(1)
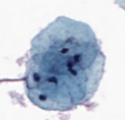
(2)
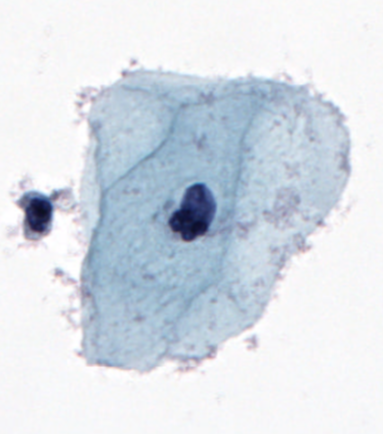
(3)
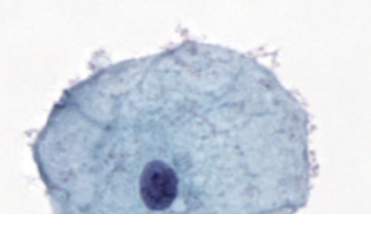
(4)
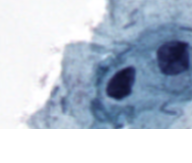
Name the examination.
Papanicolaou-stained cervical cytology.
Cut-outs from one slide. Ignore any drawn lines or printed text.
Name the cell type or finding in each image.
Image 1: intermediate squamous cell(s)
Image 2: intermediate squamous cell(s)
Image 3: intermediate squamous cell(s)
Image 4: intermediate squamous cell(s)